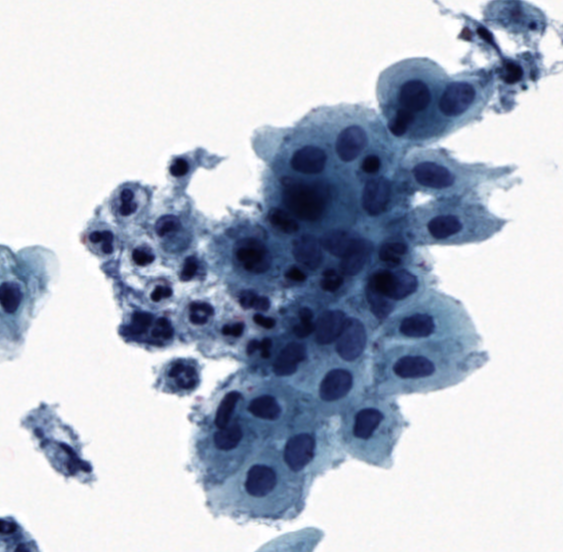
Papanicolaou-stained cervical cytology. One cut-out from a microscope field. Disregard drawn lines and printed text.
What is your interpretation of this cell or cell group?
Squamous metaplasia.